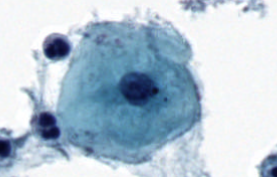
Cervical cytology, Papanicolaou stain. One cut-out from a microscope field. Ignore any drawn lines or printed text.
Intermediate squamous cell(s). Category: normal cellular component.